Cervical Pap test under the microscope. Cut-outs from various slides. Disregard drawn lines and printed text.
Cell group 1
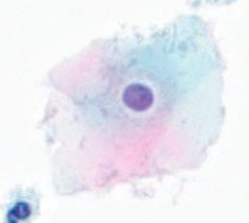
Read as superficial squamous cell(s).
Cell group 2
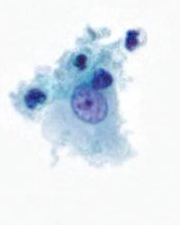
Seen here: squamous cell(s) with repair (category: non-neoplastic finding).
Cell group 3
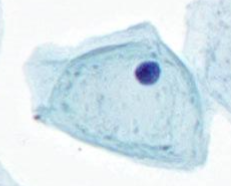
Interpretation: intermediate squamous cell(s).